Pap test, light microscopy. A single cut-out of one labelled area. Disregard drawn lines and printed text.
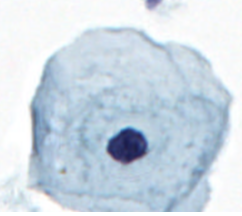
Finding: intermediate squamous cell(s)
Category: normal cellular component